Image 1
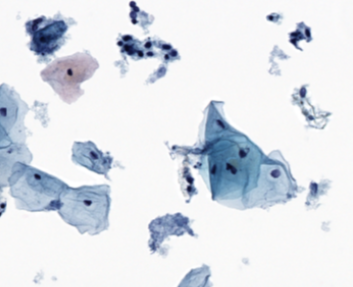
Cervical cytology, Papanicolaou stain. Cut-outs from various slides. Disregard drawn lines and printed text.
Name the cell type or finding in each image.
Superficial squamous cell(s). Category: normal cellular component.
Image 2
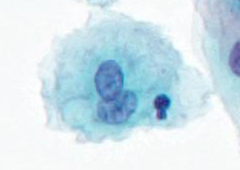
Seen here: intermediate squamous cell(s) (category: normal cellular component).
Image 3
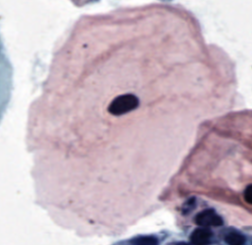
This shows superficial squamous cell(s).
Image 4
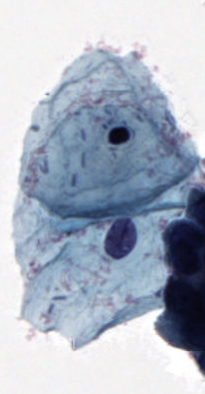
Intermediate squamous cell(s). Category: normal cellular component.
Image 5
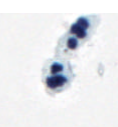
Read as neutrophil(s).
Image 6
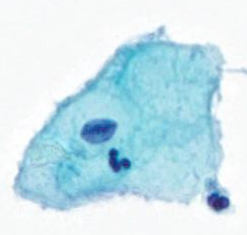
This shows intermediate squamous cell(s).
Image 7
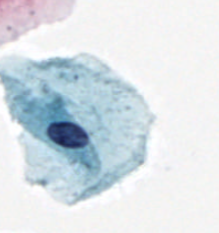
Intermediate squamous cell(s).
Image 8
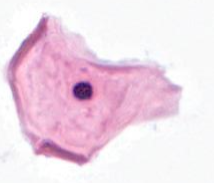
This shows superficial squamous cell(s).